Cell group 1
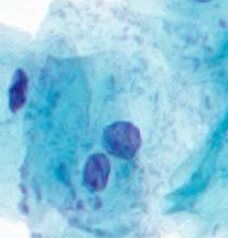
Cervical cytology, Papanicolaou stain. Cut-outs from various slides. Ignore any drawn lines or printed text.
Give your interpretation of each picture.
Interpretation: shift in flora suggestive of bacterial vaginosis.
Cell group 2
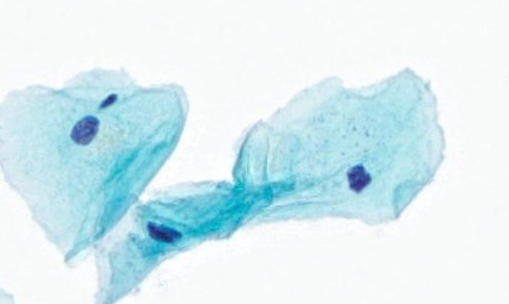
This shows intermediate squamous cell(s).
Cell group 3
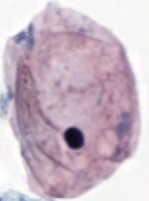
Superficial squamous cell(s).
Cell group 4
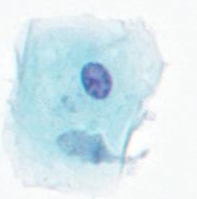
Intermediate squamous cell(s). Category: normal cellular component.
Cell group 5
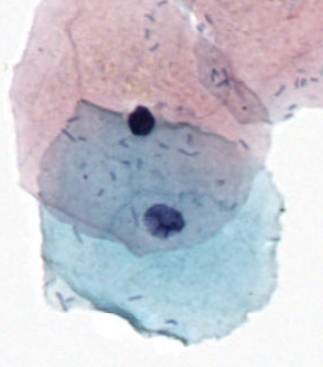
This shows superficial squamous cell(s).
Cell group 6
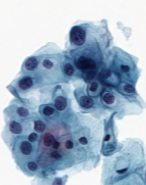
This shows low-grade squamous intraepithelial lesion (LSIL).